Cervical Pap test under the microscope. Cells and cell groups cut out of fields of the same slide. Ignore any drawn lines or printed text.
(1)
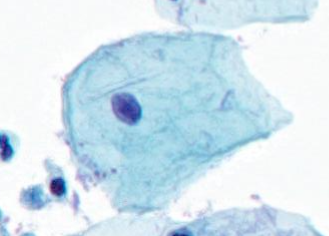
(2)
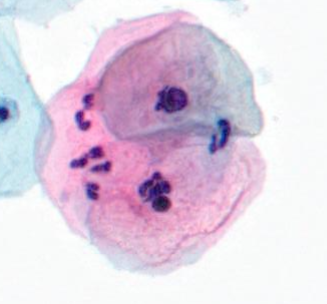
Image 1: intermediate squamous cell(s)
Image 2: superficial squamous cell(s)